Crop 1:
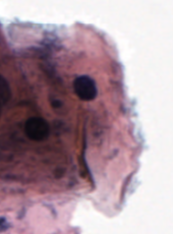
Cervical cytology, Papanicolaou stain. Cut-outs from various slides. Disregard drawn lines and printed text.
{"finding": "superficial squamous cell(s)", "category": "normal cellular component"}
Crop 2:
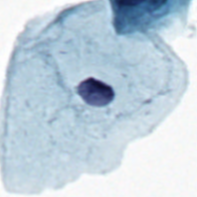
{"finding": "intermediate squamous cell(s)", "category": "normal cellular component"}
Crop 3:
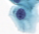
{"finding": "ASC-US", "category": "epithelial cell abnormality, squamous"}
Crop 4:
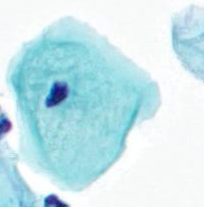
{"finding": "superficial squamous cell(s)", "category": "normal cellular component"}
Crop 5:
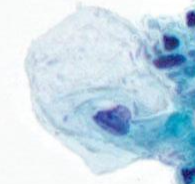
{"finding": "intermediate squamous cell(s)", "category": "normal cellular component"}
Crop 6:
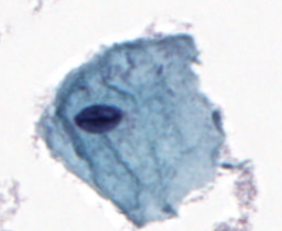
{"finding": "intermediate squamous cell(s)", "category": "normal cellular component"}
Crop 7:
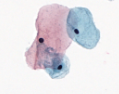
{"finding": "superficial squamous cell(s)", "category": "normal cellular component"}
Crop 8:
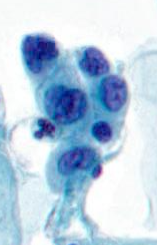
{"finding": "endocervical cell(s)", "category": "normal cellular component"}